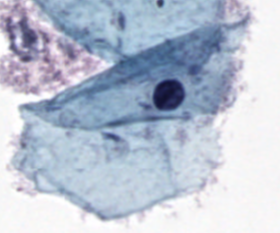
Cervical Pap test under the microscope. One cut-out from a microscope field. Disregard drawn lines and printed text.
Intermediate squamous cell(s).